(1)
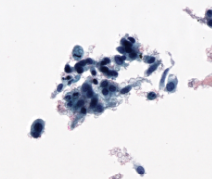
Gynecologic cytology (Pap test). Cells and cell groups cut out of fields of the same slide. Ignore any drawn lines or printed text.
Atypical squamous cells, cannot exclude HSIL (ASC-H). Category: epithelial cell abnormality, squamous.
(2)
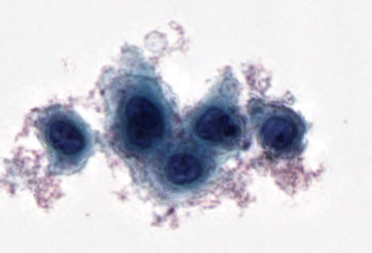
HSIL. Category: epithelial cell abnormality, squamous.
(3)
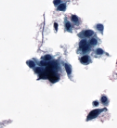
Read as atypical squamous cells, cannot exclude HSIL (ASC-H).